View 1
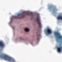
Cervical cytology, Papanicolaou stain.
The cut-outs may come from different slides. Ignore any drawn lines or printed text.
Superficial squamous cell(s). Category: normal cellular component.
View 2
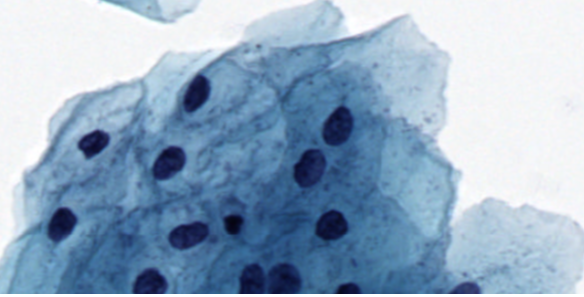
This shows intermediate squamous cell(s).
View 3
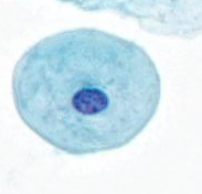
This shows intermediate squamous cell(s).